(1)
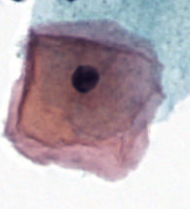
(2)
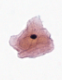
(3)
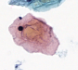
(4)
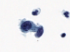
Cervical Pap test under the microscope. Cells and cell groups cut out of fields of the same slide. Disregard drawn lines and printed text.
Image 1: superficial squamous cell(s)
Image 2: superficial squamous cell(s)
Image 3: superficial squamous cell(s)
Image 4: high-grade squamous intraepithelial lesion (HSIL)